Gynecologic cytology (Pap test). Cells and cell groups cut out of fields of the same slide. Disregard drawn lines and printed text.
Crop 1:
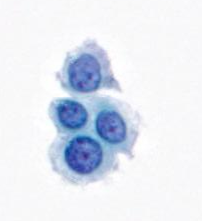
Read as high-grade squamous intraepithelial lesion (HSIL).
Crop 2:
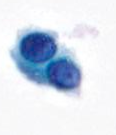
Seen here: high-grade squamous intraepithelial lesion (HSIL) (category: epithelial cell abnormality, squamous).
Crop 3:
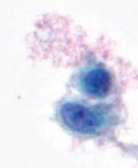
High-grade squamous intraepithelial lesion (HSIL). Category: epithelial cell abnormality, squamous.
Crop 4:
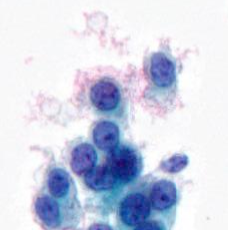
Interpretation: high-grade squamous intraepithelial lesion (HSIL).
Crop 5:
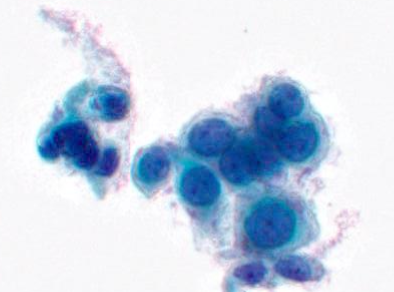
The finding here is high-grade squamous intraepithelial lesion (HSIL).